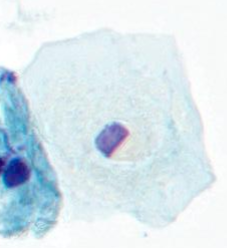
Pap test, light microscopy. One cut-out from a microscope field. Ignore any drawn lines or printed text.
Read as intermediate squamous cell(s).